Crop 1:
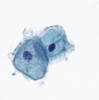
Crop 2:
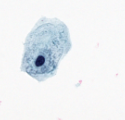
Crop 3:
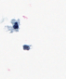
Gynecologic cytology (Pap test).
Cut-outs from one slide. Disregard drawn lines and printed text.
Crop 1: intermediate squamous cell(s)
Crop 2: intermediate squamous cell(s)
Crop 3: neutrophil(s)